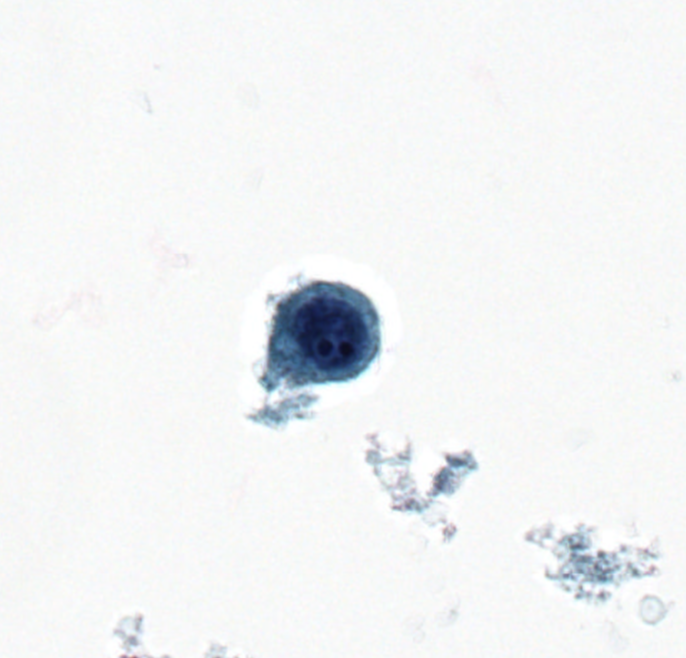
Papanicolaou-stained cervical cytology.
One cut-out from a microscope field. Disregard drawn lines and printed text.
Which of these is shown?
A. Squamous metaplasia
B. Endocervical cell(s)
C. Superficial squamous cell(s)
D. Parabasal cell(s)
B. Endocervical cell(s)